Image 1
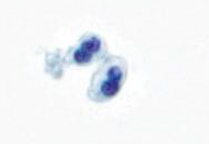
Cervical cytology, Papanicolaou stain.
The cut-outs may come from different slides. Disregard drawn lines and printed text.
Finding: polymorphonuclear neutrophil(s)
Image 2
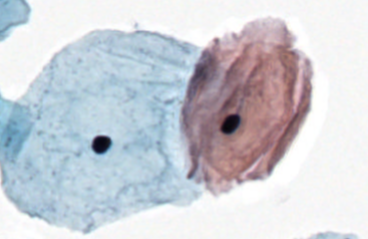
Finding: superficial squamous cell(s)
Category: normal cellular component
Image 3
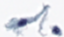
Finding: endocervical cell(s)
Category: normal cellular component
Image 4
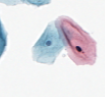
Finding: superficial squamous cell(s)
Category: normal cellular component